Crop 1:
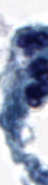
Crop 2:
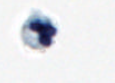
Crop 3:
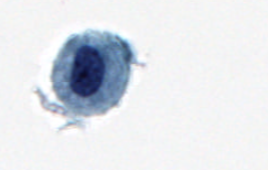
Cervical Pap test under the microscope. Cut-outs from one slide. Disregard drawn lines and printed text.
Crop 1: polymorphonuclear neutrophil(s)
Crop 2: polymorphonuclear neutrophil(s)
Crop 3: parabasal cell(s)